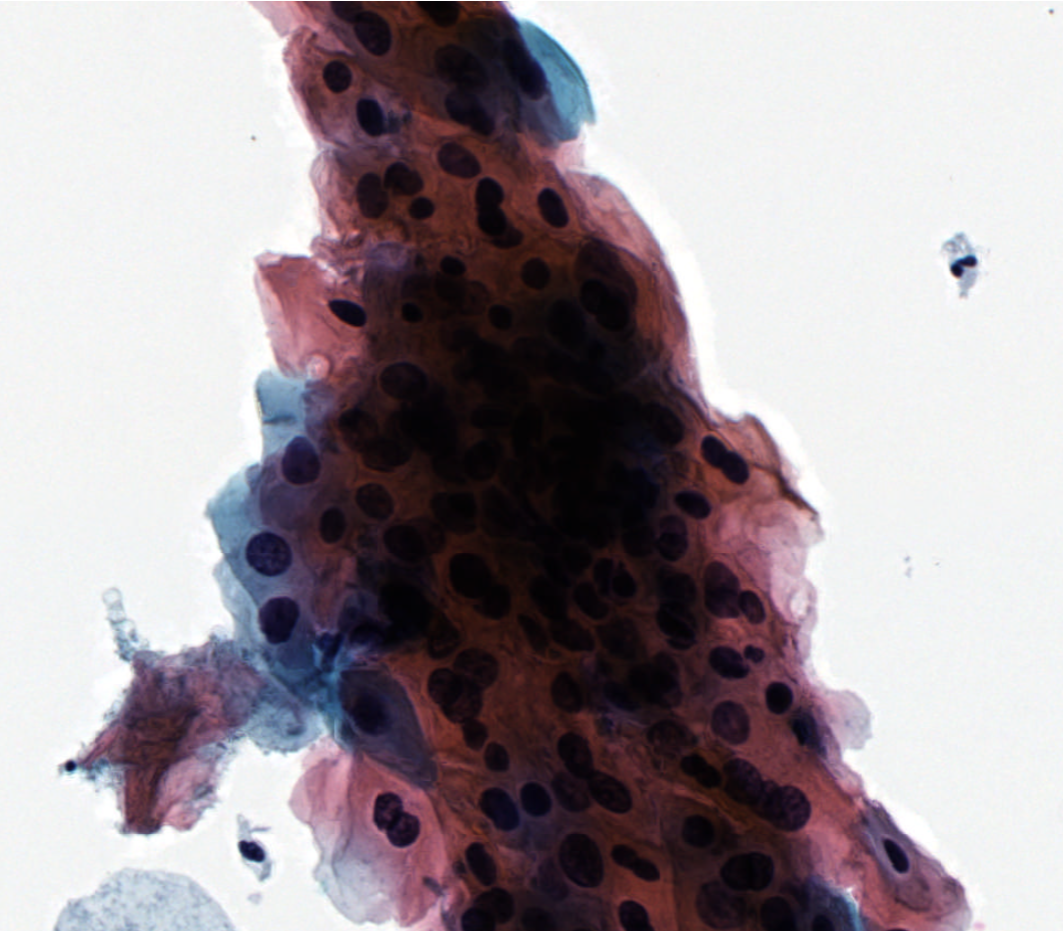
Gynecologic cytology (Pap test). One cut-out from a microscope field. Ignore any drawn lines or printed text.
Read as ASC-US.